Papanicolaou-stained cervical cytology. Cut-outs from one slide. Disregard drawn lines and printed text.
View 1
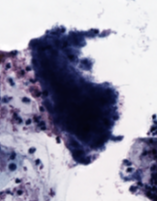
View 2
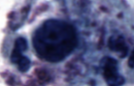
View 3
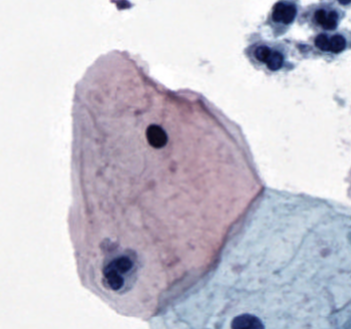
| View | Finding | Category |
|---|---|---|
| 1 | Actinomyces spp. | organism |
| 2 | ASC-H | epithelial cell abnormality, squamous |
| 3 | superficial squamous cell(s) | normal cellular component |